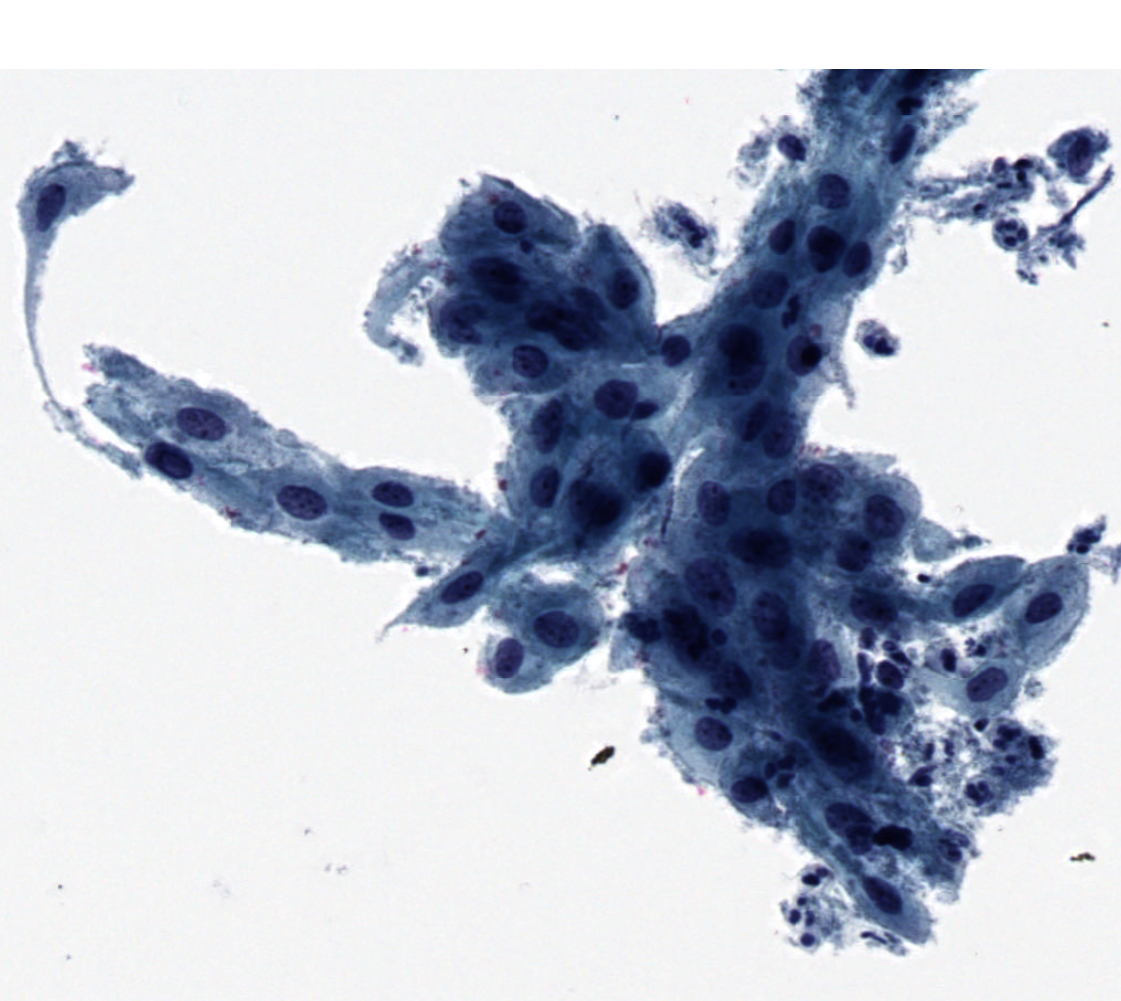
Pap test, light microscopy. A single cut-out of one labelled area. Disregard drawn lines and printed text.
The finding here is squamous metaplasia.